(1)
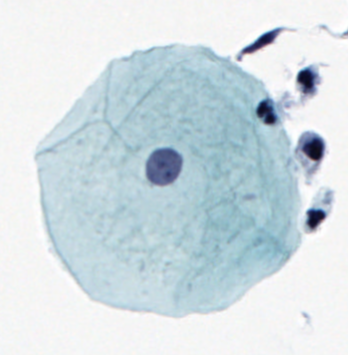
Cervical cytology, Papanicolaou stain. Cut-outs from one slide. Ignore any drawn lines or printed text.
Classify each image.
Interpretation: intermediate squamous cell(s).
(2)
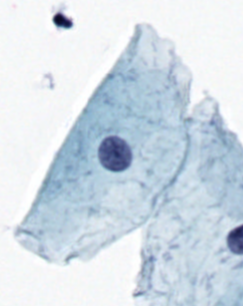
Seen here: intermediate squamous cell(s) (category: normal cellular component).
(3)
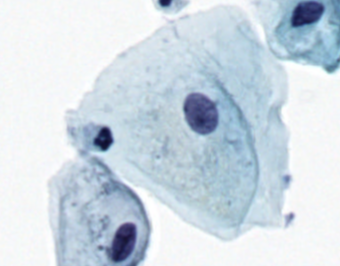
Read as intermediate squamous cell(s).
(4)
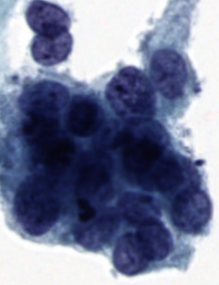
Read as high-grade squamous intraepithelial lesion (HSIL).
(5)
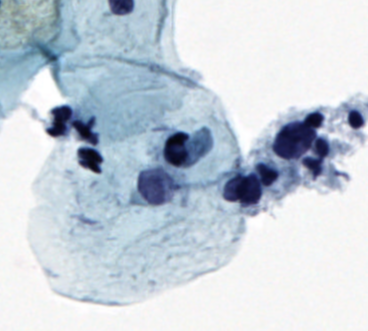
Interpretation: intermediate squamous cell(s).